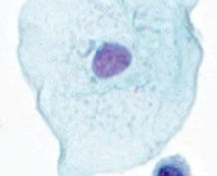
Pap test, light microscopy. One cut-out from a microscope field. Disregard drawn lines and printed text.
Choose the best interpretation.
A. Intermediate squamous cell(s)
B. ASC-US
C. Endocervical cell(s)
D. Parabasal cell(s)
A. Intermediate squamous cell(s)